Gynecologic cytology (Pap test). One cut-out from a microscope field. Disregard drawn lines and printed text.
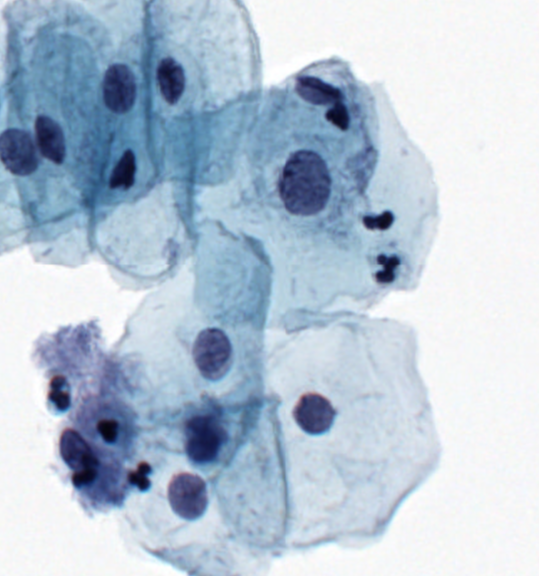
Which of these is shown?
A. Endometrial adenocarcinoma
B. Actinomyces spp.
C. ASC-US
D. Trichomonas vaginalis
C. ASC-US